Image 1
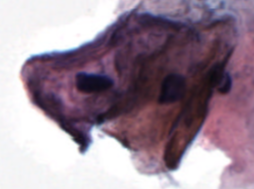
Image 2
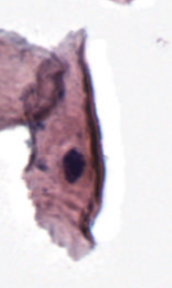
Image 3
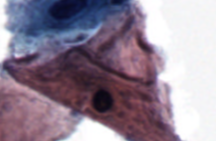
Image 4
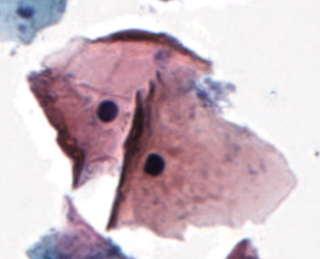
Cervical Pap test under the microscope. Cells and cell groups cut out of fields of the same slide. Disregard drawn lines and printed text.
Image 1: atypical squamous cells of undetermined significance (ASC-US)
Image 2: superficial squamous cell(s)
Image 3: superficial squamous cell(s)
Image 4: superficial squamous cell(s)